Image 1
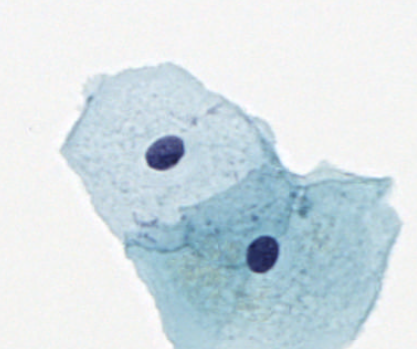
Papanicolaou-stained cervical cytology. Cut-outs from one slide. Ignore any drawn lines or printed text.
{"finding": "intermediate squamous cell(s)", "category": "normal cellular component"}
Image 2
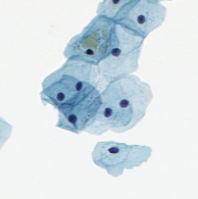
{"finding": "intermediate squamous cell(s)", "category": "normal cellular component"}
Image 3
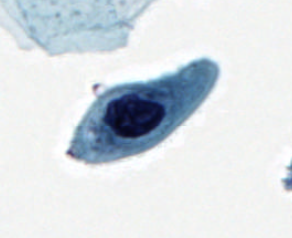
{"finding": "ASC-H", "category": "epithelial cell abnormality, squamous"}
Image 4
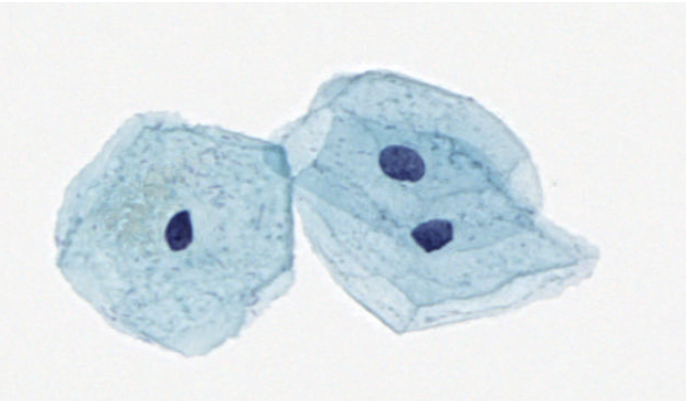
{"finding": "intermediate squamous cell(s)", "category": "normal cellular component"}